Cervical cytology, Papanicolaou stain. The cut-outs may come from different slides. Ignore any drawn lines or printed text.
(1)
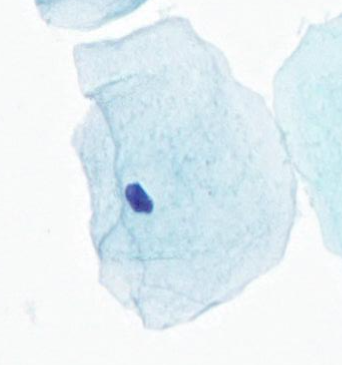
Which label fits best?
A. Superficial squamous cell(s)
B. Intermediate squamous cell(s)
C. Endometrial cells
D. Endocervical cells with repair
B. Intermediate squamous cell(s)
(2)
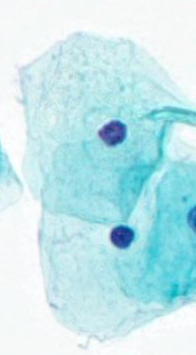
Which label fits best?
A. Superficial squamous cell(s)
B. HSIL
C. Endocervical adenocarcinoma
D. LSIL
A. Superficial squamous cell(s)